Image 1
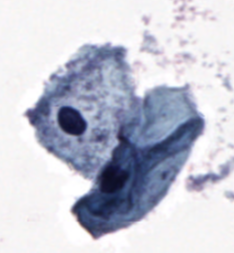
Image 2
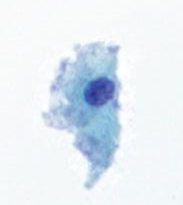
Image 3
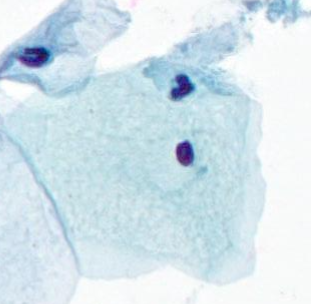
Papanicolaou-stained cervical cytology.
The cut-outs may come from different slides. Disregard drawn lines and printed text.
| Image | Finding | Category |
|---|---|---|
| 1 | superficial squamous cell(s) | normal cellular component |
| 2 | shift in flora suggestive of bacterial vaginosis | organism |
| 3 | superficial squamous cell(s) | normal cellular component |